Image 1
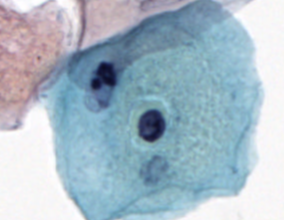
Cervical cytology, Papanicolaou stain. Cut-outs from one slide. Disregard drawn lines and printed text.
Interpretation: intermediate squamous cell(s).
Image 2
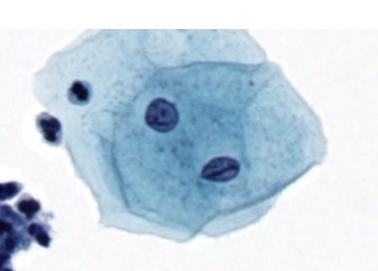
Intermediate squamous cell(s).
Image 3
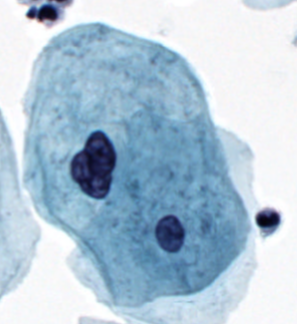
Read as ASC-US.